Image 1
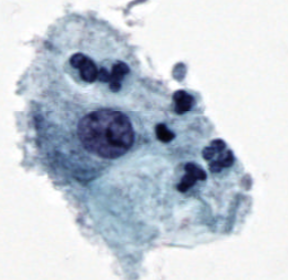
Papanicolaou-stained cervical cytology.
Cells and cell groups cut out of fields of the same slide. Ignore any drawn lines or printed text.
{"finding": "squamous cell(s) with repair", "category": "non-neoplastic finding"}
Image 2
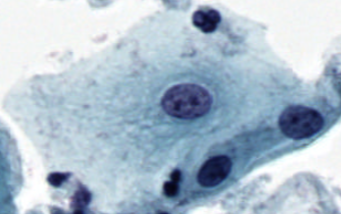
{"finding": "squamous cell(s) with repair", "category": "non-neoplastic finding"}
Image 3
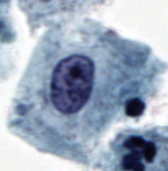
{"finding": "ASC-US", "category": "epithelial cell abnormality, squamous"}
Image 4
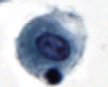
{"finding": "basal cell(s)", "category": "normal cellular component"}
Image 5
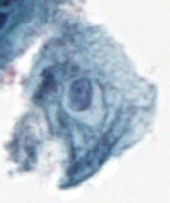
{"finding": "intermediate squamous cell(s)", "category": "normal cellular component"}